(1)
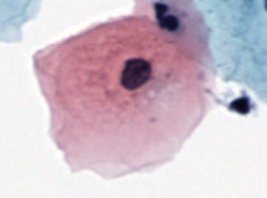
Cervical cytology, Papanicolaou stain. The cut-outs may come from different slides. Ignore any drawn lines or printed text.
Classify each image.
The finding here is superficial squamous cell(s).
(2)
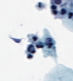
Read as neutrophil(s).
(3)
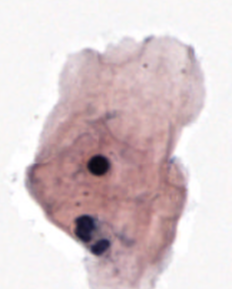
Superficial squamous cell(s). Category: normal cellular component.
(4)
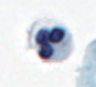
This shows neutrophil(s).
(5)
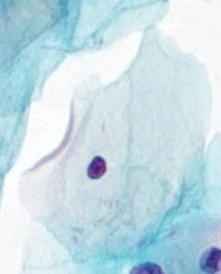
Superficial squamous cell(s).